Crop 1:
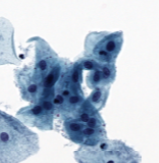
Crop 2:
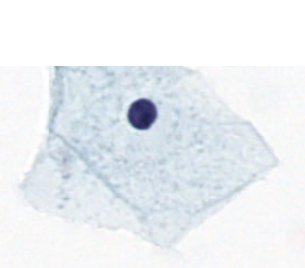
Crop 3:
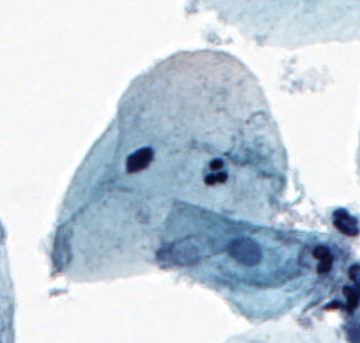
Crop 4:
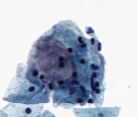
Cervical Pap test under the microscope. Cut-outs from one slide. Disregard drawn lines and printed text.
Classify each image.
Crop 1: squamous metaplasia
Crop 2: intermediate squamous cell(s)
Crop 3: intermediate squamous cell(s)
Crop 4: Gardnerella vaginalis (shift in flora suggestive of bacterial vaginosis)